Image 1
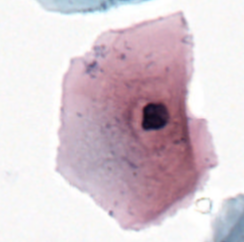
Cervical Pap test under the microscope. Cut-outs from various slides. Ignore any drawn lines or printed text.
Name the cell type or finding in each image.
The finding here is superficial squamous cell(s).
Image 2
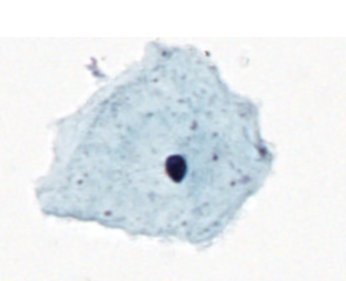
This shows superficial squamous cell(s).
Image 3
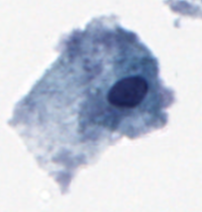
This shows Gardnerella vaginalis (shift in flora suggestive of bacterial vaginosis).
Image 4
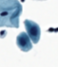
Read as squamous metaplasia.
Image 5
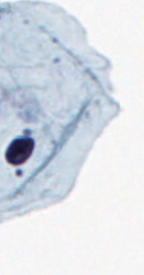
Intermediate squamous cell(s). Category: normal cellular component.